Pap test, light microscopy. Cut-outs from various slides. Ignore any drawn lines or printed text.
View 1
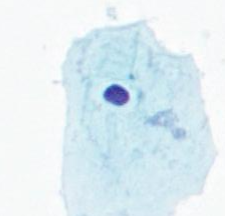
Superficial squamous cell(s).
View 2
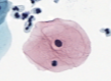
This shows superficial squamous cell(s).
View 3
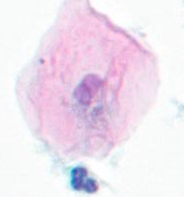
Superficial squamous cell(s).
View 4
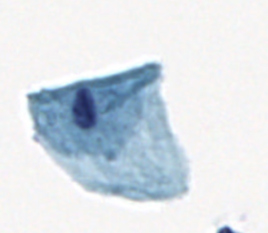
The finding here is superficial squamous cell(s).
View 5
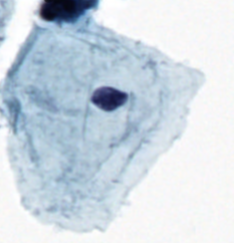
This shows intermediate squamous cell(s).